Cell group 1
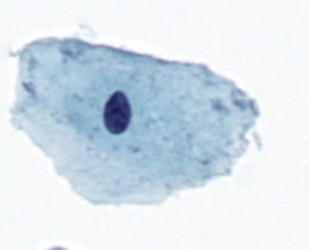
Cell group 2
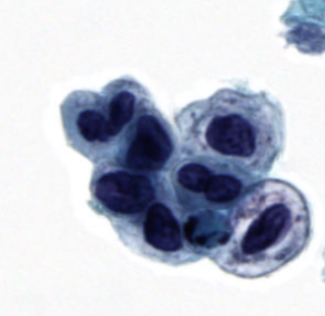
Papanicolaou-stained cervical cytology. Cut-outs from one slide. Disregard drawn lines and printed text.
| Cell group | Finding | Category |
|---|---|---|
| 1 | intermediate squamous cell(s) | normal cellular component |
| 2 | HSIL | epithelial cell abnormality, squamous |